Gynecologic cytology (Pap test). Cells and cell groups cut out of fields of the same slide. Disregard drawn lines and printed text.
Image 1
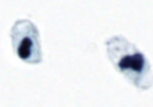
This shows polymorphonuclear neutrophil(s).
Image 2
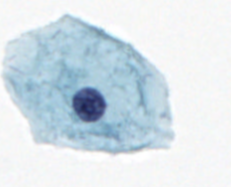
Seen here: intermediate squamous cell(s) (category: normal cellular component).